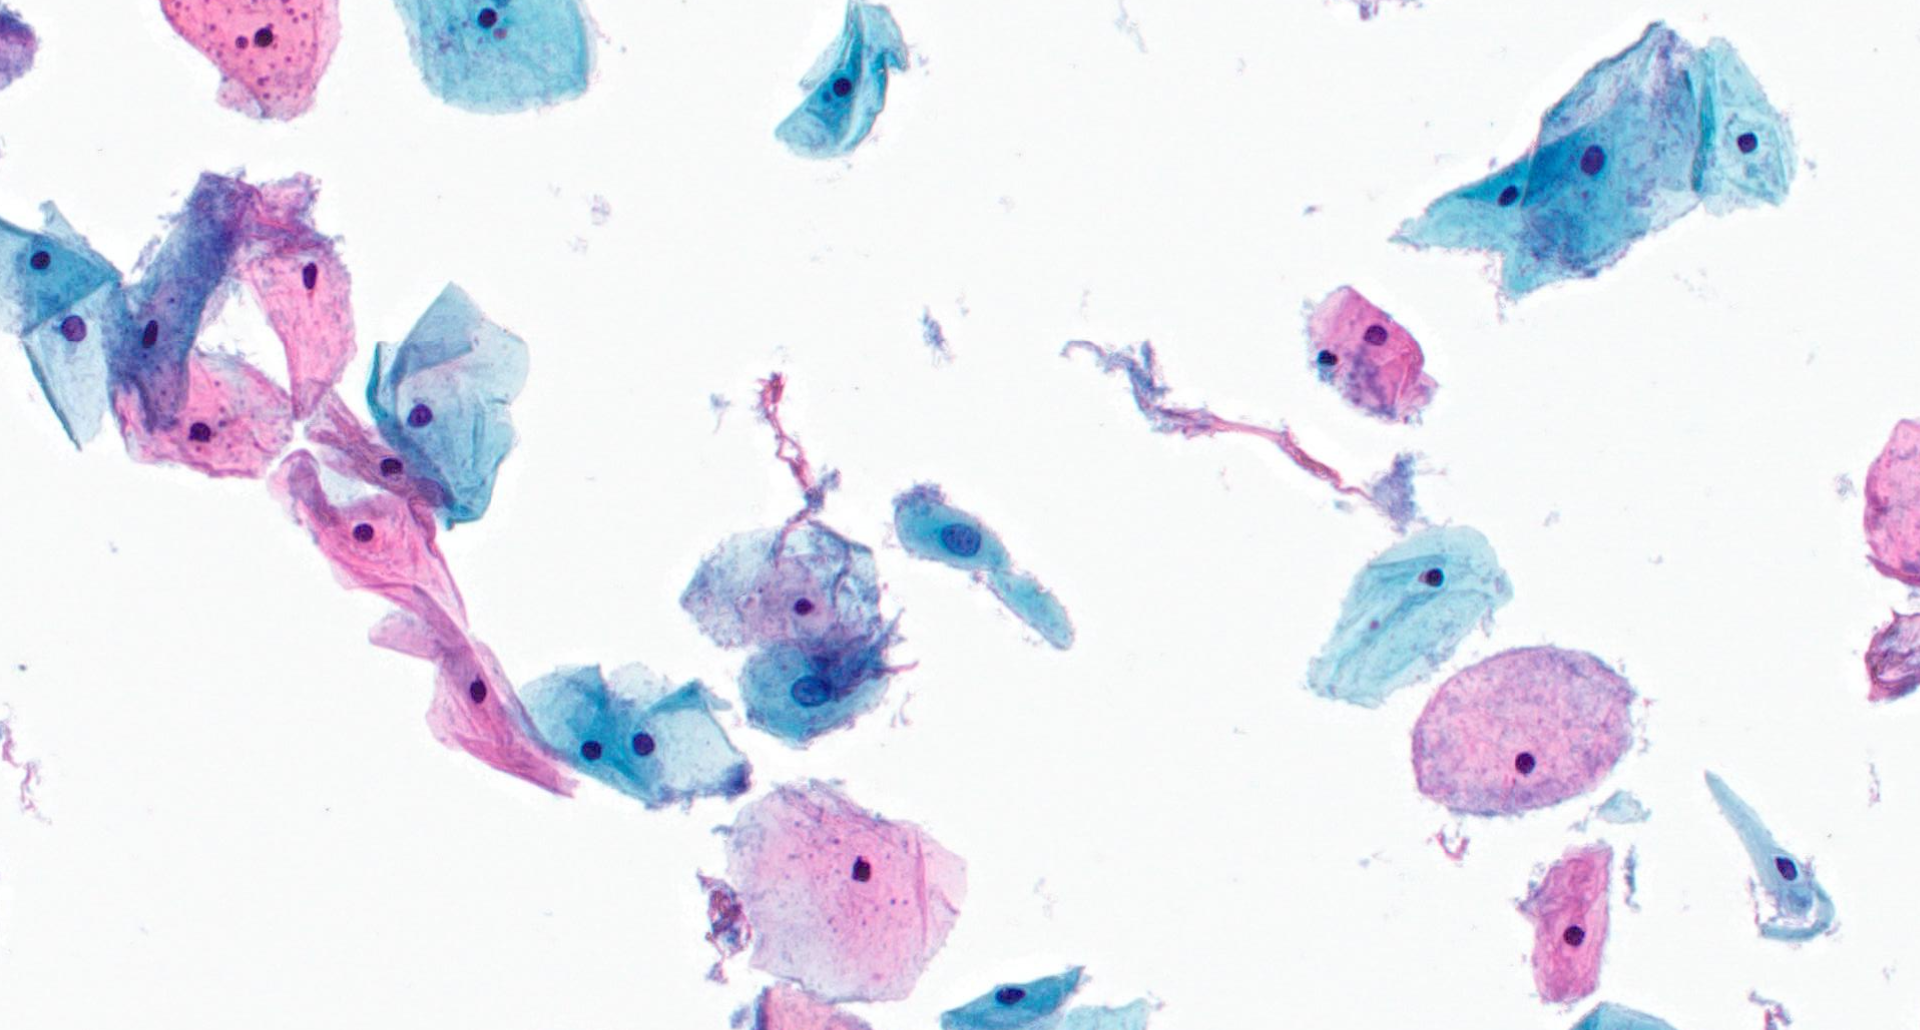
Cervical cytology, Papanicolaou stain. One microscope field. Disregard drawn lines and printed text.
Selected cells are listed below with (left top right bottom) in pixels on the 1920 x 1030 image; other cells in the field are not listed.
- (367 580 578 803): superficial squamous cell(s)
- (876 449 1103 674): squamous metaplasia
- (1385 9 1844 335): superficial squamous cell(s)
- (1404 626 1668 838): superficial squamous cell(s)
- (1507 827 1660 1018): superficial squamous cell(s)